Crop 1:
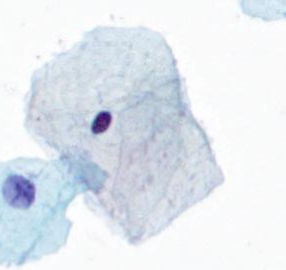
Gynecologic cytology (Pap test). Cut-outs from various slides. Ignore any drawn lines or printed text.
{"finding": "superficial squamous cell(s)", "category": "normal cellular component"}
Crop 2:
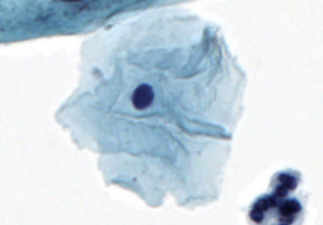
{"finding": "superficial squamous cell(s)", "category": "normal cellular component"}
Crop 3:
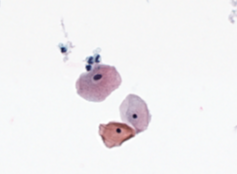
{"finding": "superficial squamous cell(s)", "category": "normal cellular component"}